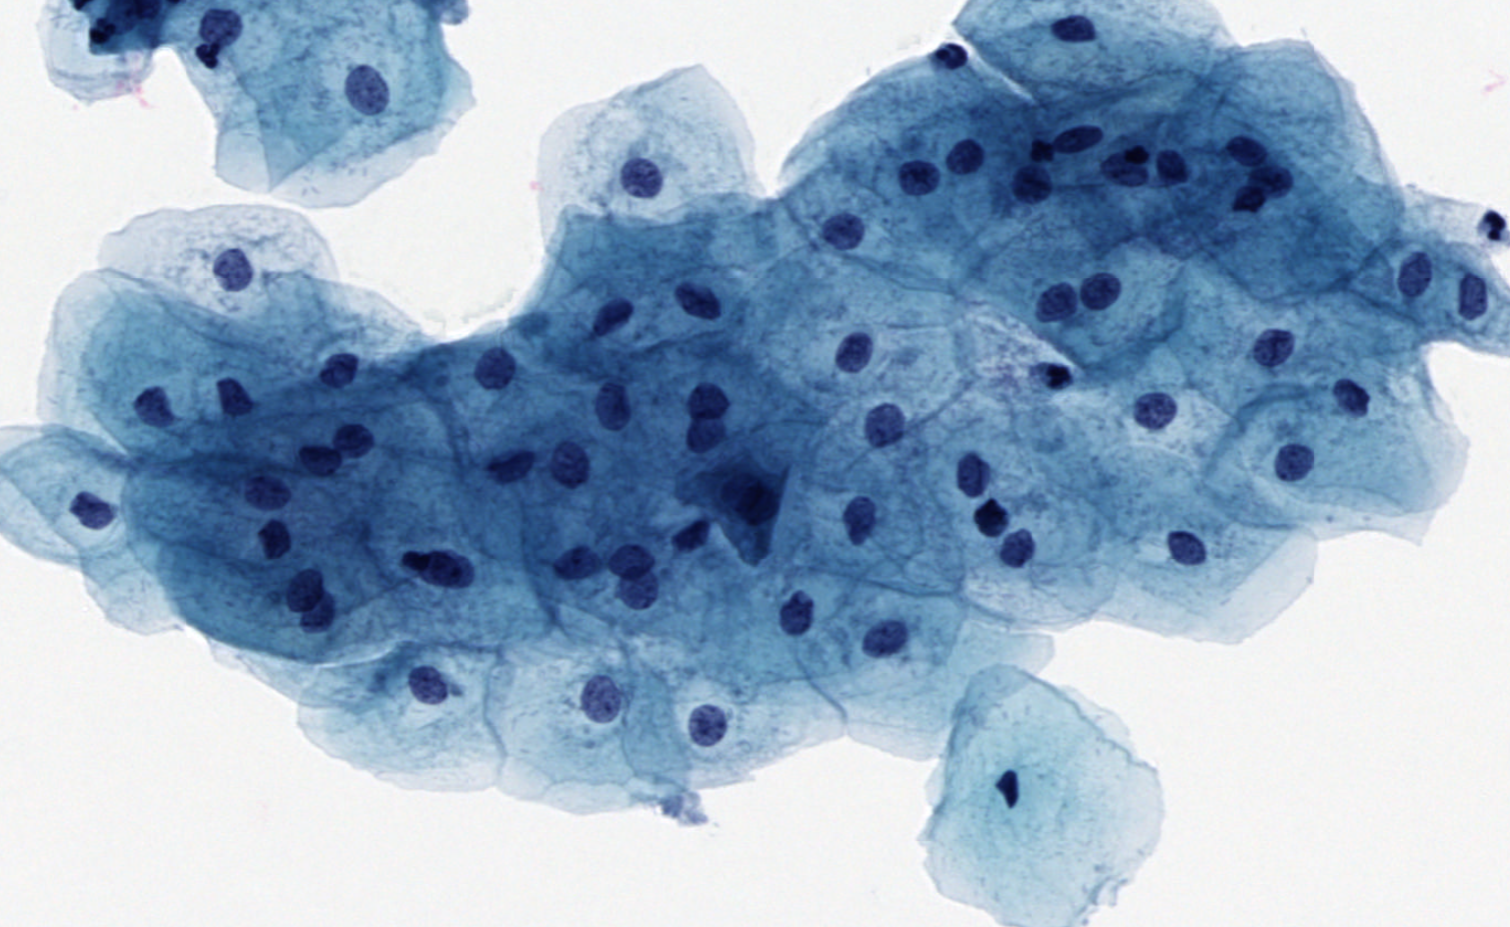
Cervical Pap test under the microscope.
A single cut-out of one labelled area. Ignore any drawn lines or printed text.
Finding: ASC-US
Category: epithelial cell abnormality, squamous